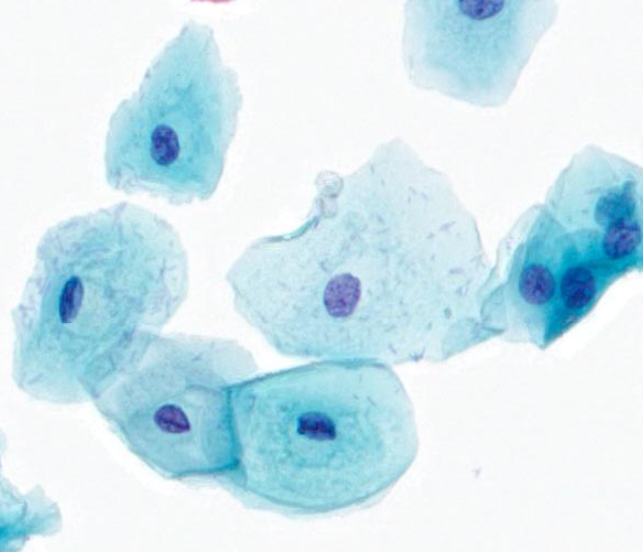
Gynecologic cytology (Pap test).
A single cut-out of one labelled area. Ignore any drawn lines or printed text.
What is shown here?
Intermediate squamous cell(s). Category: normal cellular component.